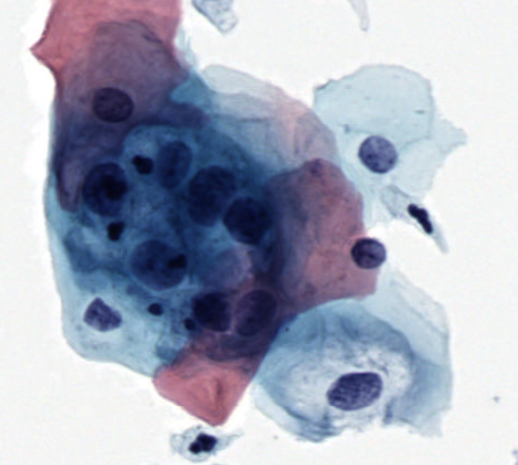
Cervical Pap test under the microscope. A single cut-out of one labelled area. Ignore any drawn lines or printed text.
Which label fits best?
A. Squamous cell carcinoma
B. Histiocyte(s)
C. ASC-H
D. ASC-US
D. ASC-US